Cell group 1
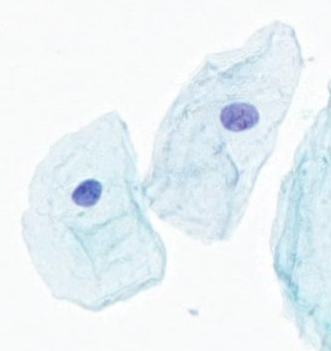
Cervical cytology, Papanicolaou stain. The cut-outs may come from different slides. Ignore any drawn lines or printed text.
{"finding": "intermediate squamous cell(s)", "category": "normal cellular component"}
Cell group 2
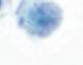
{"finding": "Trichomonas vaginalis", "category": "organism"}
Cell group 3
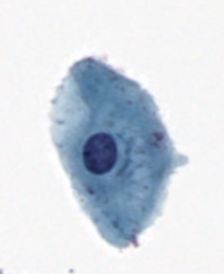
{"finding": "squamous metaplasia", "category": "non-neoplastic finding"}
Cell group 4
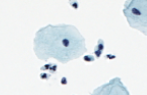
{"finding": "intermediate squamous cell(s)", "category": "normal cellular component"}
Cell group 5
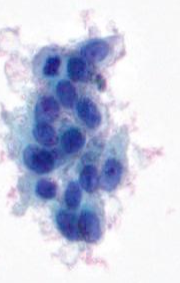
{"finding": "HSIL", "category": "epithelial cell abnormality, squamous"}